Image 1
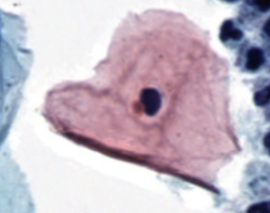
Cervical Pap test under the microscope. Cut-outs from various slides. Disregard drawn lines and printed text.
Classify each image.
Read as superficial squamous cell(s).
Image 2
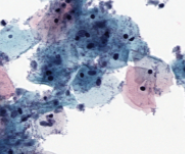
Read as Gardnerella vaginalis (shift in flora suggestive of bacterial vaginosis).
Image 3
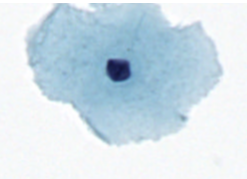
This shows superficial squamous cell(s).
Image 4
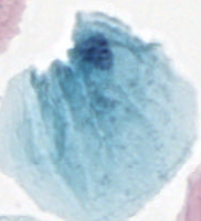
Interpretation: intermediate squamous cell(s).
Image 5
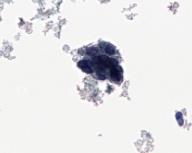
This shows high-grade squamous intraepithelial lesion (HSIL).